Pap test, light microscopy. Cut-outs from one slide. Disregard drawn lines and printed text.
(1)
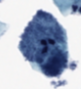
Gardnerella vaginalis. Category: organism.
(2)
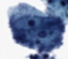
Gardnerella vaginalis. Category: organism.
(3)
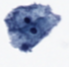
Seen here: Gardnerella vaginalis (category: organism).
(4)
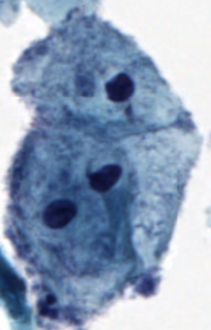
The finding here is Gardnerella vaginalis.
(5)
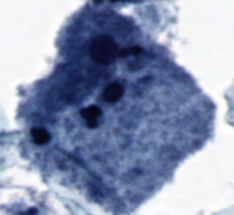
Interpretation: Gardnerella vaginalis.